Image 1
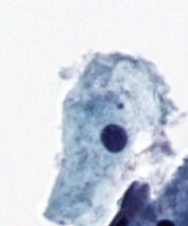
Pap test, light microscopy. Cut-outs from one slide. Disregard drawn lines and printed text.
The finding here is intermediate squamous cell(s).
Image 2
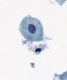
Seen here: parabasal cell(s) (category: normal cellular component).
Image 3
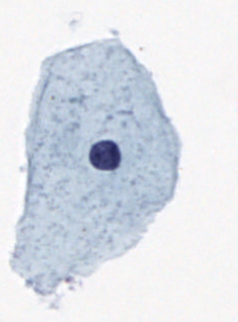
This shows intermediate squamous cell(s).
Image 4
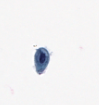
Squamous metaplasia.
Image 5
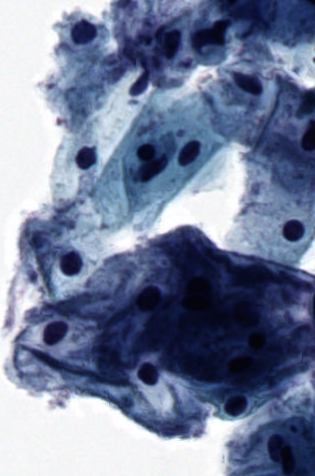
Intermediate squamous cell(s).
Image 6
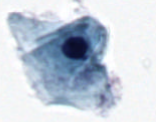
Seen here: intermediate squamous cell(s) (category: normal cellular component).
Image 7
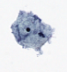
Seen here: Gardnerella vaginalis (shift in flora suggestive of bacterial vaginosis) (category: organism).
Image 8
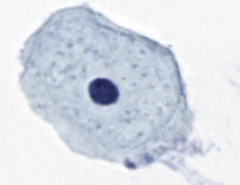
Seen here: intermediate squamous cell(s) (category: normal cellular component).